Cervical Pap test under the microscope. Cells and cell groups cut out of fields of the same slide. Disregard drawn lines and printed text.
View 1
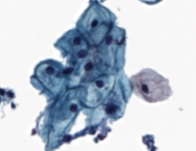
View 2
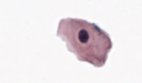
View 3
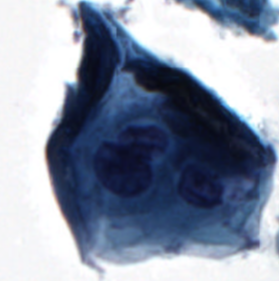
View 1: superficial squamous cell(s)
View 2: keratotic change
View 3: atypical squamous cells of undetermined significance (ASC-US)